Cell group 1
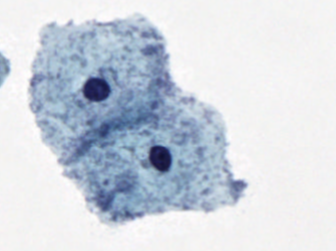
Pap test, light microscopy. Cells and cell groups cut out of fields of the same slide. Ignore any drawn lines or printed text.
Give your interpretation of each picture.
Read as intermediate squamous cell(s).
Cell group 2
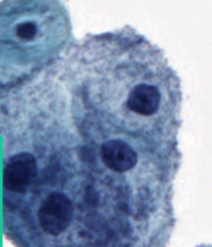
Read as Gardnerella vaginalis (shift in flora suggestive of bacterial vaginosis).
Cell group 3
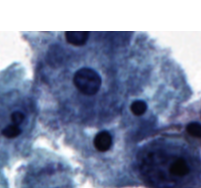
Gardnerella vaginalis (shift in flora suggestive of bacterial vaginosis).
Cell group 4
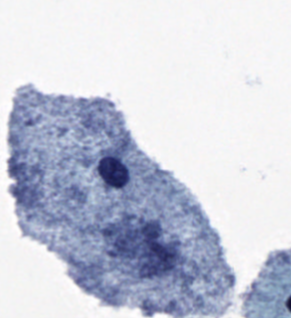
Seen here: intermediate squamous cell(s) (category: normal cellular component).
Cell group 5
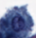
The finding here is low-grade squamous intraepithelial lesion (LSIL).
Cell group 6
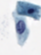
Low-grade squamous intraepithelial lesion (LSIL).